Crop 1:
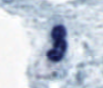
Pap test, light microscopy.
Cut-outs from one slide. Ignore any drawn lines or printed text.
Interpretation: neutrophil(s).
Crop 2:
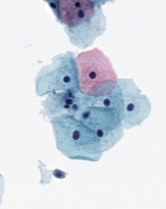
Read as Gardnerella vaginalis.
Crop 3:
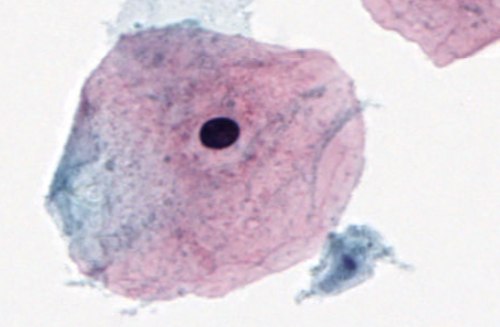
Gardnerella vaginalis. Category: organism.